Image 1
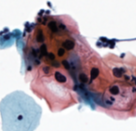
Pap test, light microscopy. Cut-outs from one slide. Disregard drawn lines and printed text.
Low-grade squamous intraepithelial lesion (LSIL). Category: epithelial cell abnormality, squamous.
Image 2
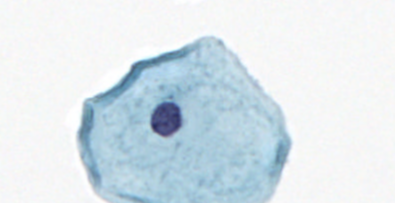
Intermediate squamous cell(s).
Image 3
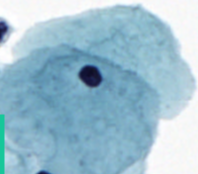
Seen here: superficial squamous cell(s) (category: normal cellular component).
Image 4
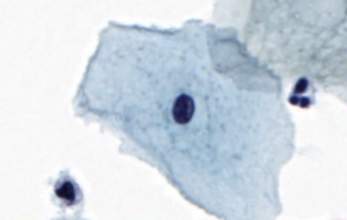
The finding here is intermediate squamous cell(s).
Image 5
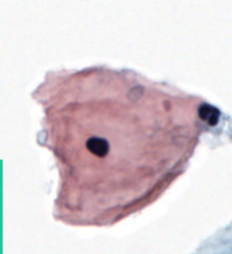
Seen here: superficial squamous cell(s) (category: normal cellular component).